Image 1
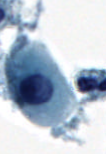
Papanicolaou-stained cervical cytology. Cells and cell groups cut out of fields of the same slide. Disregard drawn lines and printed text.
Finding: parabasal cell(s)
Category: normal cellular component
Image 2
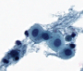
Finding: parabasal cell(s)
Category: normal cellular component
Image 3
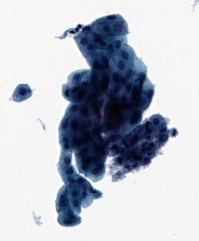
Finding: parabasal cell(s)
Category: normal cellular component
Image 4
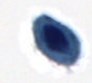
Finding: parabasal cell(s)
Category: normal cellular component
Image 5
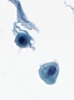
Finding: parabasal cell(s)
Category: normal cellular component